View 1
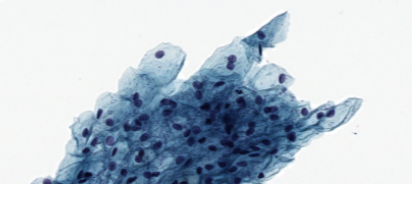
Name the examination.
Gynecologic cytology (Pap test).
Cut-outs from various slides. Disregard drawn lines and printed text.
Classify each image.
The finding here is intermediate squamous cell(s).
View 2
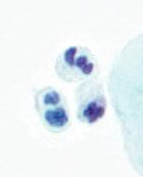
Interpretation: polymorphonuclear neutrophil(s).
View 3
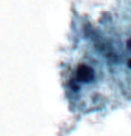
Seen here: intermediate squamous cell(s) (category: normal cellular component).
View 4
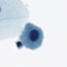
This shows squamous metaplasia.
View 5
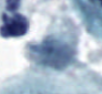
Trichomonas vaginalis. Category: organism.